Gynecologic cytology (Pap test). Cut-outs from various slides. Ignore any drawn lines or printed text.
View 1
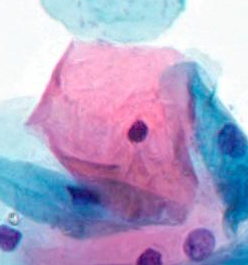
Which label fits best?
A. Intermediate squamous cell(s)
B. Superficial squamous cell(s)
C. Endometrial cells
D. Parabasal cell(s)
B. Superficial squamous cell(s)
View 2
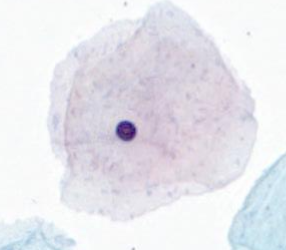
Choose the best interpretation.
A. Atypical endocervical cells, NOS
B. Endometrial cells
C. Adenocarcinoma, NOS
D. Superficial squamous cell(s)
D. Superficial squamous cell(s)
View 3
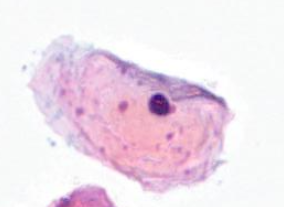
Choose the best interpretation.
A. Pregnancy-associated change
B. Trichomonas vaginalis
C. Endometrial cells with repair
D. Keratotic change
D. Keratotic change